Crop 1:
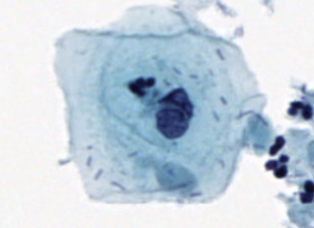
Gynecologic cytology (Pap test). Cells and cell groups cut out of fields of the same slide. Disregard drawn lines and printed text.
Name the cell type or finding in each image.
Intermediate squamous cell(s).
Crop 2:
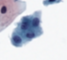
Squamous metaplasia. Category: non-neoplastic finding.
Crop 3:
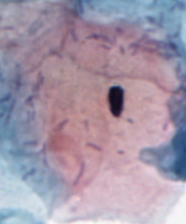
The finding here is superficial squamous cell(s).
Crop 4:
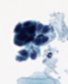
Seen here: endocervical glandular cell(s) (category: normal cellular component).
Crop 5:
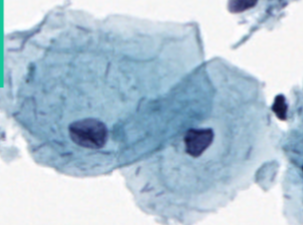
Interpretation: intermediate squamous cell(s).